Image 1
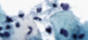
Cervical Pap test under the microscope.
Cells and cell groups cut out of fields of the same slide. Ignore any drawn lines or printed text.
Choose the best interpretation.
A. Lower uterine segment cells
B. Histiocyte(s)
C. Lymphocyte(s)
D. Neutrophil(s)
D. Neutrophil(s)
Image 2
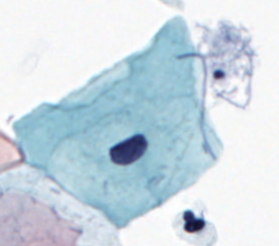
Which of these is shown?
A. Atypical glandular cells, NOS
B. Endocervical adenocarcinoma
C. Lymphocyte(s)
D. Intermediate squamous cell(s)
D. Intermediate squamous cell(s)